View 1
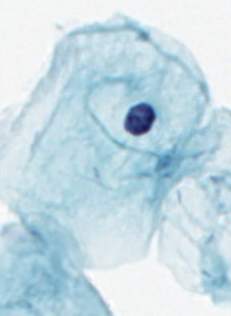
Gynecologic cytology (Pap test).
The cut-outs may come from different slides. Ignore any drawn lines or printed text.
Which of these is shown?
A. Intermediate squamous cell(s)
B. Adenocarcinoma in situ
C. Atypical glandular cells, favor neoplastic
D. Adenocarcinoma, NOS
A. Intermediate squamous cell(s)
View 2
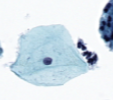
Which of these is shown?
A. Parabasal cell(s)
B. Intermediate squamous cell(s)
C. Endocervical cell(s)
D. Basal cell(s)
B. Intermediate squamous cell(s)